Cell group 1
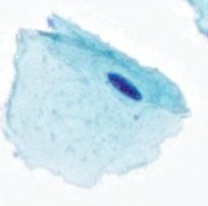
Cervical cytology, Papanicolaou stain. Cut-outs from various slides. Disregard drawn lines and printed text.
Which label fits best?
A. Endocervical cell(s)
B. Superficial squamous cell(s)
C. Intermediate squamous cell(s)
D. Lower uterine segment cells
B. Superficial squamous cell(s)
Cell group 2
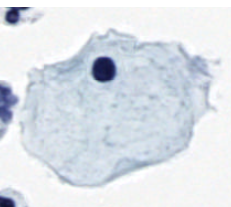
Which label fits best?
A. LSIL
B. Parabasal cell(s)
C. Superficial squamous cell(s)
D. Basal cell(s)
C. Superficial squamous cell(s)